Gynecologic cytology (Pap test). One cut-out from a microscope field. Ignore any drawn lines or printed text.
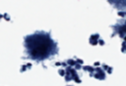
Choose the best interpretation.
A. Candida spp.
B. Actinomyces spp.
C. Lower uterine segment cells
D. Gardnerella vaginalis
B. Actinomyces spp.